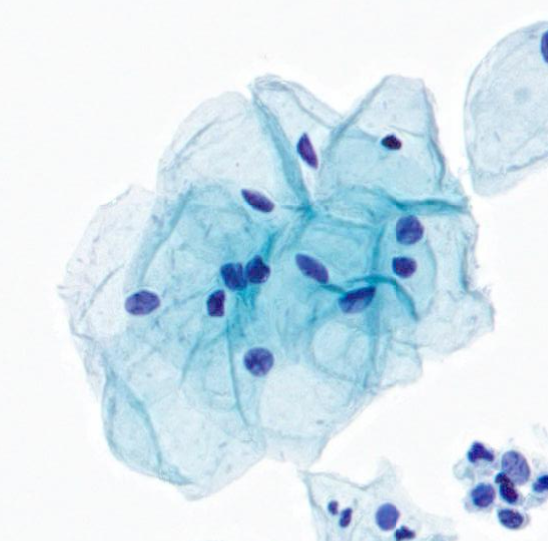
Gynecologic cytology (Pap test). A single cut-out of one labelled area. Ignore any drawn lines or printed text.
Interpretation: intermediate squamous cell(s).